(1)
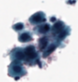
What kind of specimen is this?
Gynecologic cytology (Pap test).
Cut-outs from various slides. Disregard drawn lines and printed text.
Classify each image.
Squamous metaplasia. Category: non-neoplastic finding.
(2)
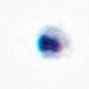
This shows neutrophil(s).
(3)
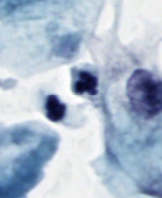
This shows neutrophil(s).
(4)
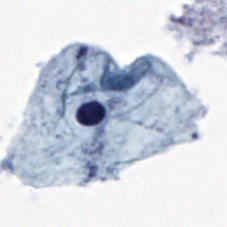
The finding here is intermediate squamous cell(s).
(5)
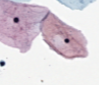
Interpretation: superficial squamous cell(s).